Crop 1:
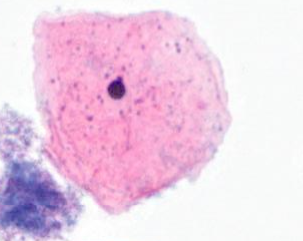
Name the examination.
Papanicolaou-stained cervical cytology.
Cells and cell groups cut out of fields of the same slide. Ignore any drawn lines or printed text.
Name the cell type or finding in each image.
Read as superficial squamous cell(s).
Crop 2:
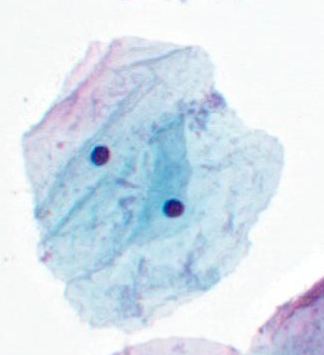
Superficial squamous cell(s). Category: normal cellular component.
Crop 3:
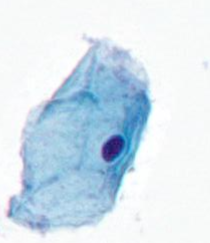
Interpretation: superficial squamous cell(s).
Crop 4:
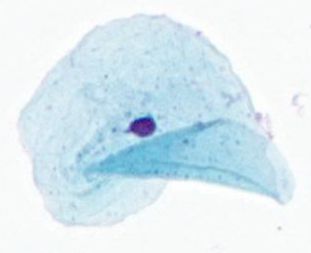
Superficial squamous cell(s).
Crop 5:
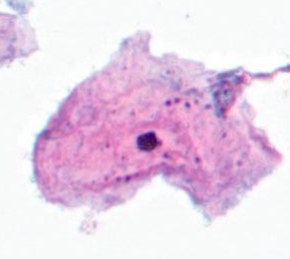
This shows superficial squamous cell(s).